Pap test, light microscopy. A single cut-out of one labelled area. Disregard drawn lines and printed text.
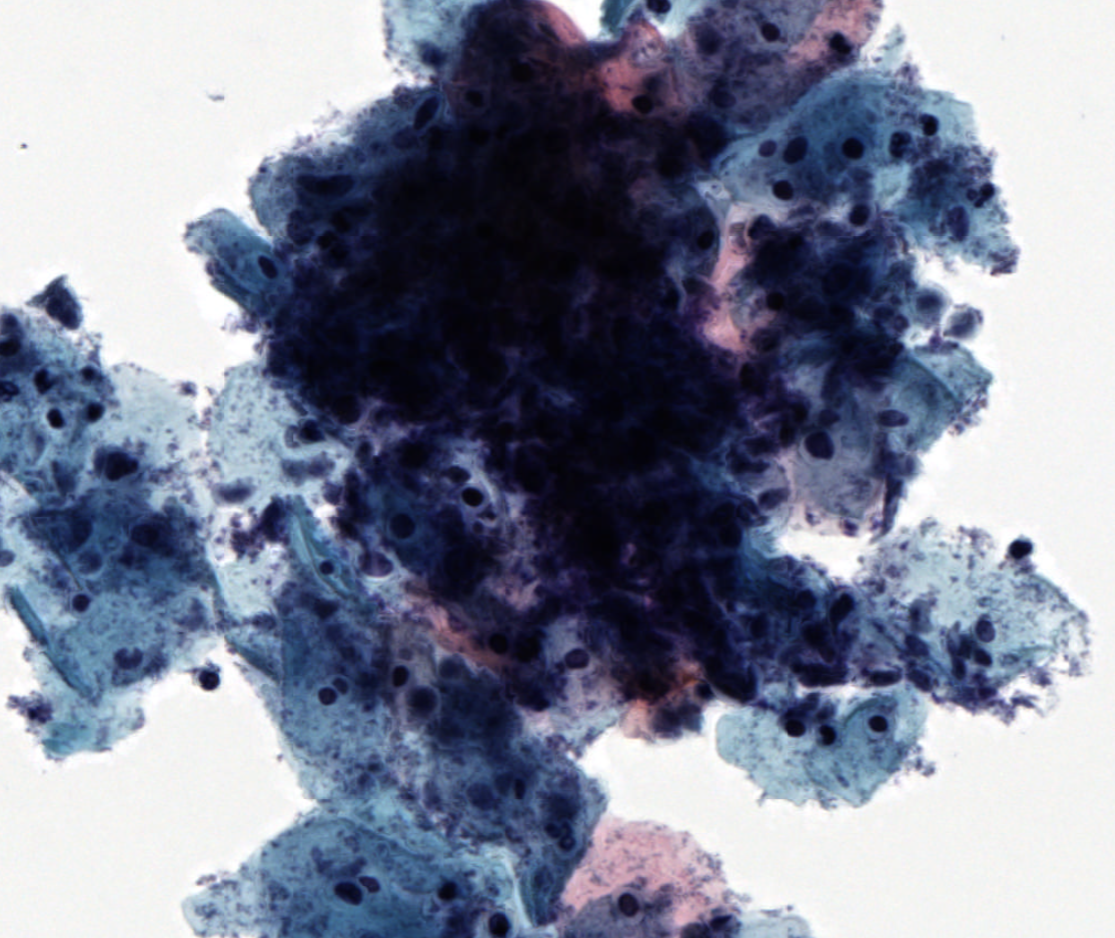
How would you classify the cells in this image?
Gardnerella vaginalis (shift in flora suggestive of bacterial vaginosis). Category: organism.